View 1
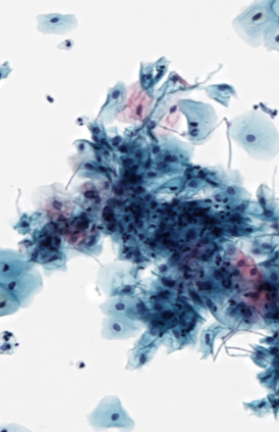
Cervical Pap test under the microscope.
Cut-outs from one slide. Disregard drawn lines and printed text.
Finding: Candida spp.
Category: organism
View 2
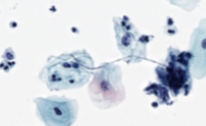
Finding: Candida spp.
Category: organism
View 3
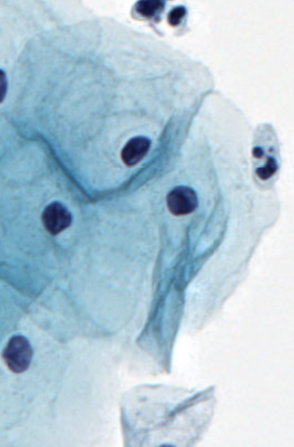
Finding: superficial squamous cell(s)
Category: normal cellular component
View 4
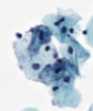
Finding: Candida spp.
Category: organism
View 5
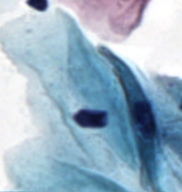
Finding: superficial squamous cell(s)
Category: normal cellular component
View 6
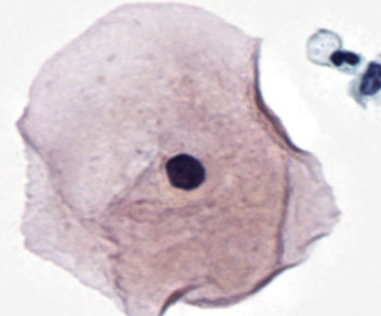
Finding: superficial squamous cell(s)
Category: normal cellular component
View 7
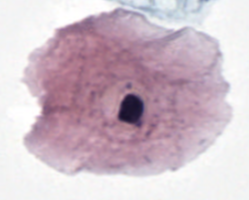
Finding: superficial squamous cell(s)
Category: normal cellular component
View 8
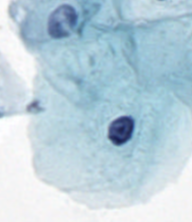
Finding: superficial squamous cell(s)
Category: normal cellular component